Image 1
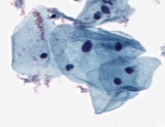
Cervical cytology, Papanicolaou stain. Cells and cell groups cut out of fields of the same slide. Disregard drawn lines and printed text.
Intermediate squamous cell(s).
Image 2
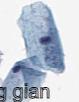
The finding here is intermediate squamous cell(s).